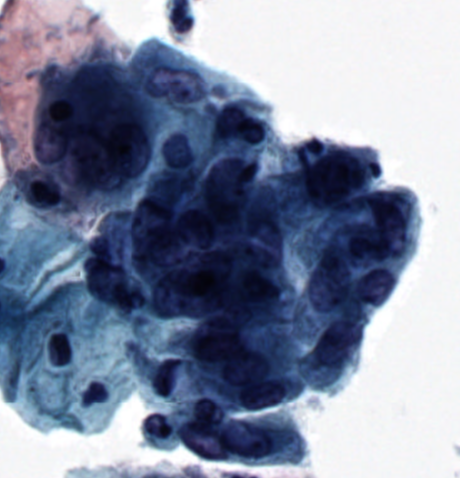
Cervical Pap test under the microscope.
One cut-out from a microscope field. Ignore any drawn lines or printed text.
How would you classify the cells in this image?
Interpretation: endocervical cell(s).